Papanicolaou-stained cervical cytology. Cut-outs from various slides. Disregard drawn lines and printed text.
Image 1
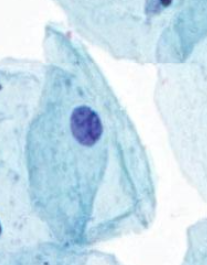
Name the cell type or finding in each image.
Interpretation: intermediate squamous cell(s).
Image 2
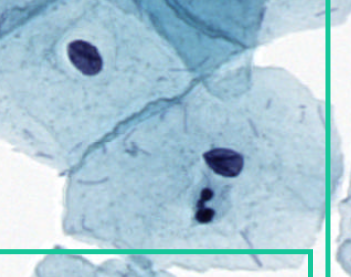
Read as intermediate squamous cell(s).
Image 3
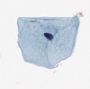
Read as intermediate squamous cell(s).
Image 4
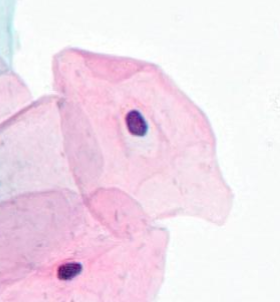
Read as superficial squamous cell(s).
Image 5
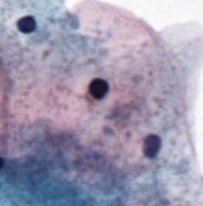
Interpretation: superficial squamous cell(s).